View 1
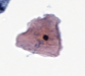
Cervical Pap test under the microscope.
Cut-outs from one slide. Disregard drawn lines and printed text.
{"finding": "superficial squamous cell(s)", "category": "normal cellular component"}
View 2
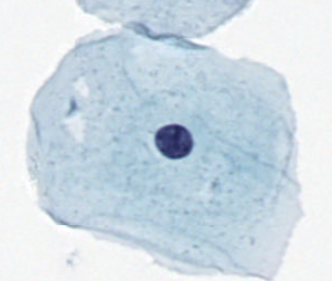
{"finding": "intermediate squamous cell(s)", "category": "normal cellular component"}